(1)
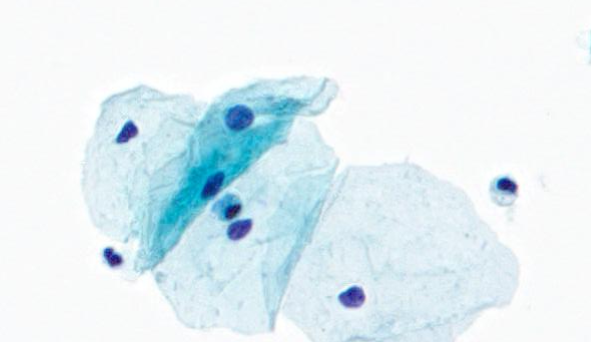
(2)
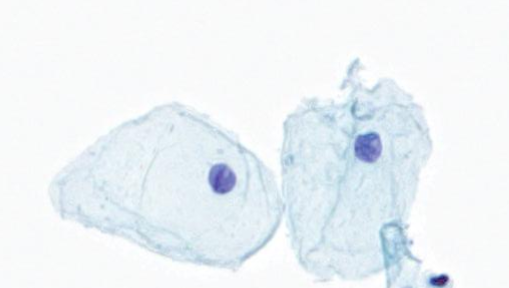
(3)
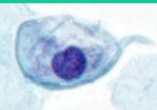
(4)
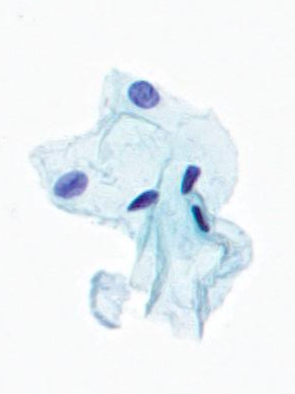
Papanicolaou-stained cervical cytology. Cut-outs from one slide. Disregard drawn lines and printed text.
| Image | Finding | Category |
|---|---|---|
| 1 | superficial squamous cell(s) | normal cellular component |
| 2 | intermediate squamous cell(s) | normal cellular component |
| 3 | low-grade squamous intraepithelial lesion (LSIL) | epithelial cell abnormality, squamous |
| 4 | intermediate squamous cell(s) | normal cellular component |